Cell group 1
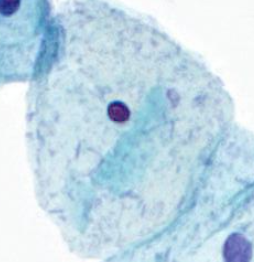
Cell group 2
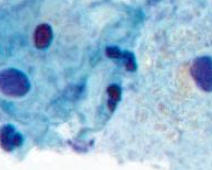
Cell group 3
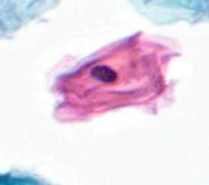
Gynecologic cytology (Pap test).
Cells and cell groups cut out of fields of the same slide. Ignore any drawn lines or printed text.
Cell group 1: superficial squamous cell(s)
Cell group 2: shift in flora suggestive of bacterial vaginosis
Cell group 3: superficial squamous cell(s)